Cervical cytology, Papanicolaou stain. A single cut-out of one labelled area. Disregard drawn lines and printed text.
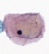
Finding: superficial squamous cell(s)
Category: normal cellular component